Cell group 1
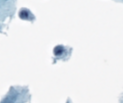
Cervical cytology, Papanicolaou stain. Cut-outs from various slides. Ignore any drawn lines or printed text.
Seen here: Trichomonas vaginalis (category: organism).
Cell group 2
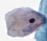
The finding here is superficial squamous cell(s).
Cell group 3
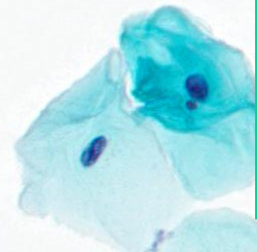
This shows intermediate squamous cell(s).
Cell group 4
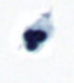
This shows polymorphonuclear neutrophil(s).
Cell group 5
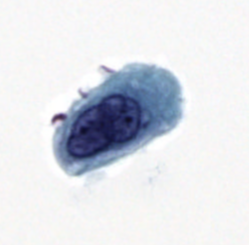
Atypical squamous cells, cannot exclude HSIL (ASC-H). Category: epithelial cell abnormality, squamous.